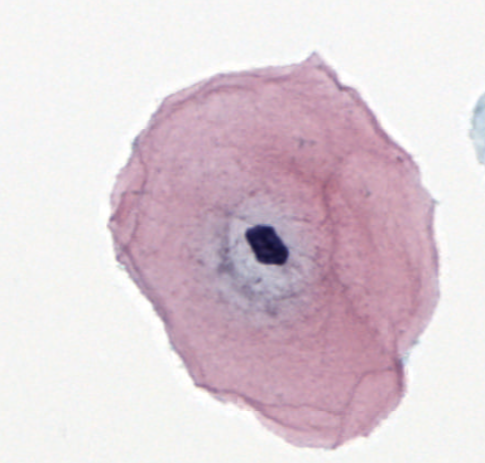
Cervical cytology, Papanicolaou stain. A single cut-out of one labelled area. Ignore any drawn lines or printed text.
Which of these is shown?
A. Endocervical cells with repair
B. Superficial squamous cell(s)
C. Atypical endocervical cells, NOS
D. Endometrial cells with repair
B. Superficial squamous cell(s)